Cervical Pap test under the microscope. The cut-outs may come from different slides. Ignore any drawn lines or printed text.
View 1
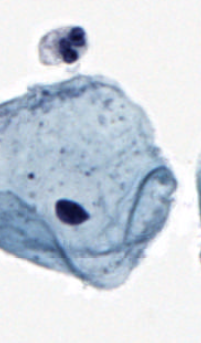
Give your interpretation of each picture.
Seen here: superficial squamous cell(s) (category: normal cellular component).
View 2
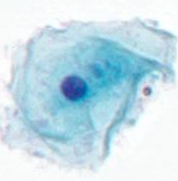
Intermediate squamous cell(s). Category: normal cellular component.
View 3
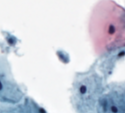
This shows Trichomonas vaginalis.
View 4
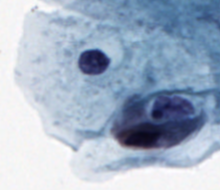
Intermediate squamous cell(s). Category: normal cellular component.
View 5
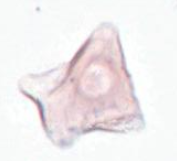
Seen here: keratotic change (category: non-neoplastic finding).